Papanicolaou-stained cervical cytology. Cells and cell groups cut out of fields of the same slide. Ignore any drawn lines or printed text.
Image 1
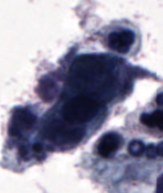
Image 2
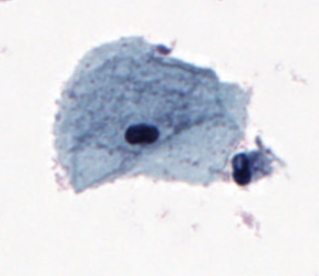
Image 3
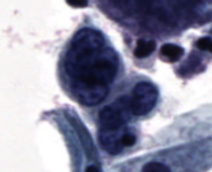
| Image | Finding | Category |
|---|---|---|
| 1 | HSV-infected cell(s) | organism |
| 2 | superficial squamous cell(s) | normal cellular component |
| 3 | HSV-infected cell(s) | organism |